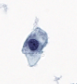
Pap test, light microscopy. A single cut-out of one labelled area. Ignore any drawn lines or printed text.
Finding: parabasal cell(s)
Category: normal cellular component